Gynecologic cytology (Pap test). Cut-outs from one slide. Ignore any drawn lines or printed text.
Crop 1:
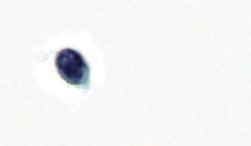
Finding: lymphocyte(s)
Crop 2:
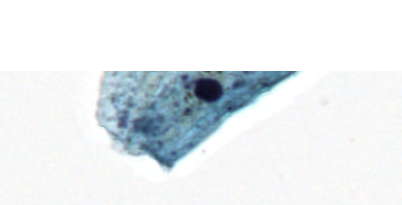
Finding: superficial squamous cell(s)
Category: normal cellular component
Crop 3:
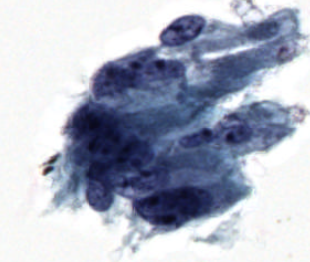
Finding: atypical glandular cells, favor neoplastic (AGC-FN)
Category: epithelial cell abnormality, glandular
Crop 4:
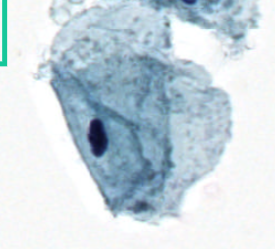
Finding: intermediate squamous cell(s)
Category: normal cellular component
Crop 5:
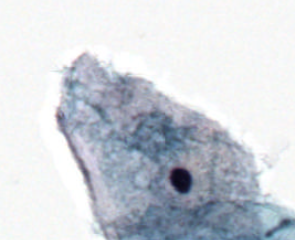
Finding: superficial squamous cell(s)
Category: normal cellular component
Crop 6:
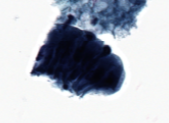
Finding: atypical endocervical cells, favor neoplastic
Category: epithelial cell abnormality, glandular